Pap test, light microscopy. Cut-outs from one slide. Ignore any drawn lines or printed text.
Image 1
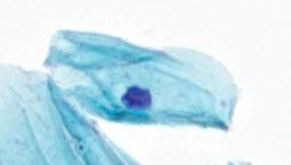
Seen here: intermediate squamous cell(s) (category: normal cellular component).
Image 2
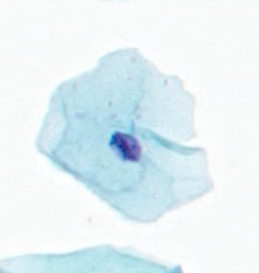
Intermediate squamous cell(s).
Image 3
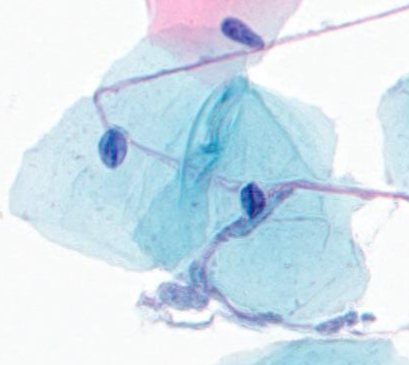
This shows intermediate squamous cell(s).